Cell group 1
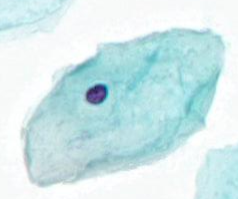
Papanicolaou-stained cervical cytology.
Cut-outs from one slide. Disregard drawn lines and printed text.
Superficial squamous cell(s). Category: normal cellular component.
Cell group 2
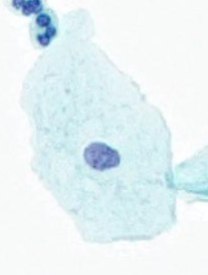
Read as intermediate squamous cell(s).
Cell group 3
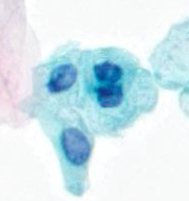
Read as squamous metaplasia.
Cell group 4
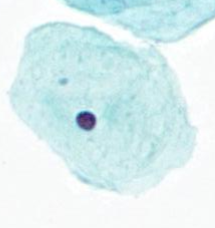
The finding here is superficial squamous cell(s).
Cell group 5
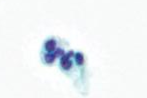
Interpretation: neutrophil(s).